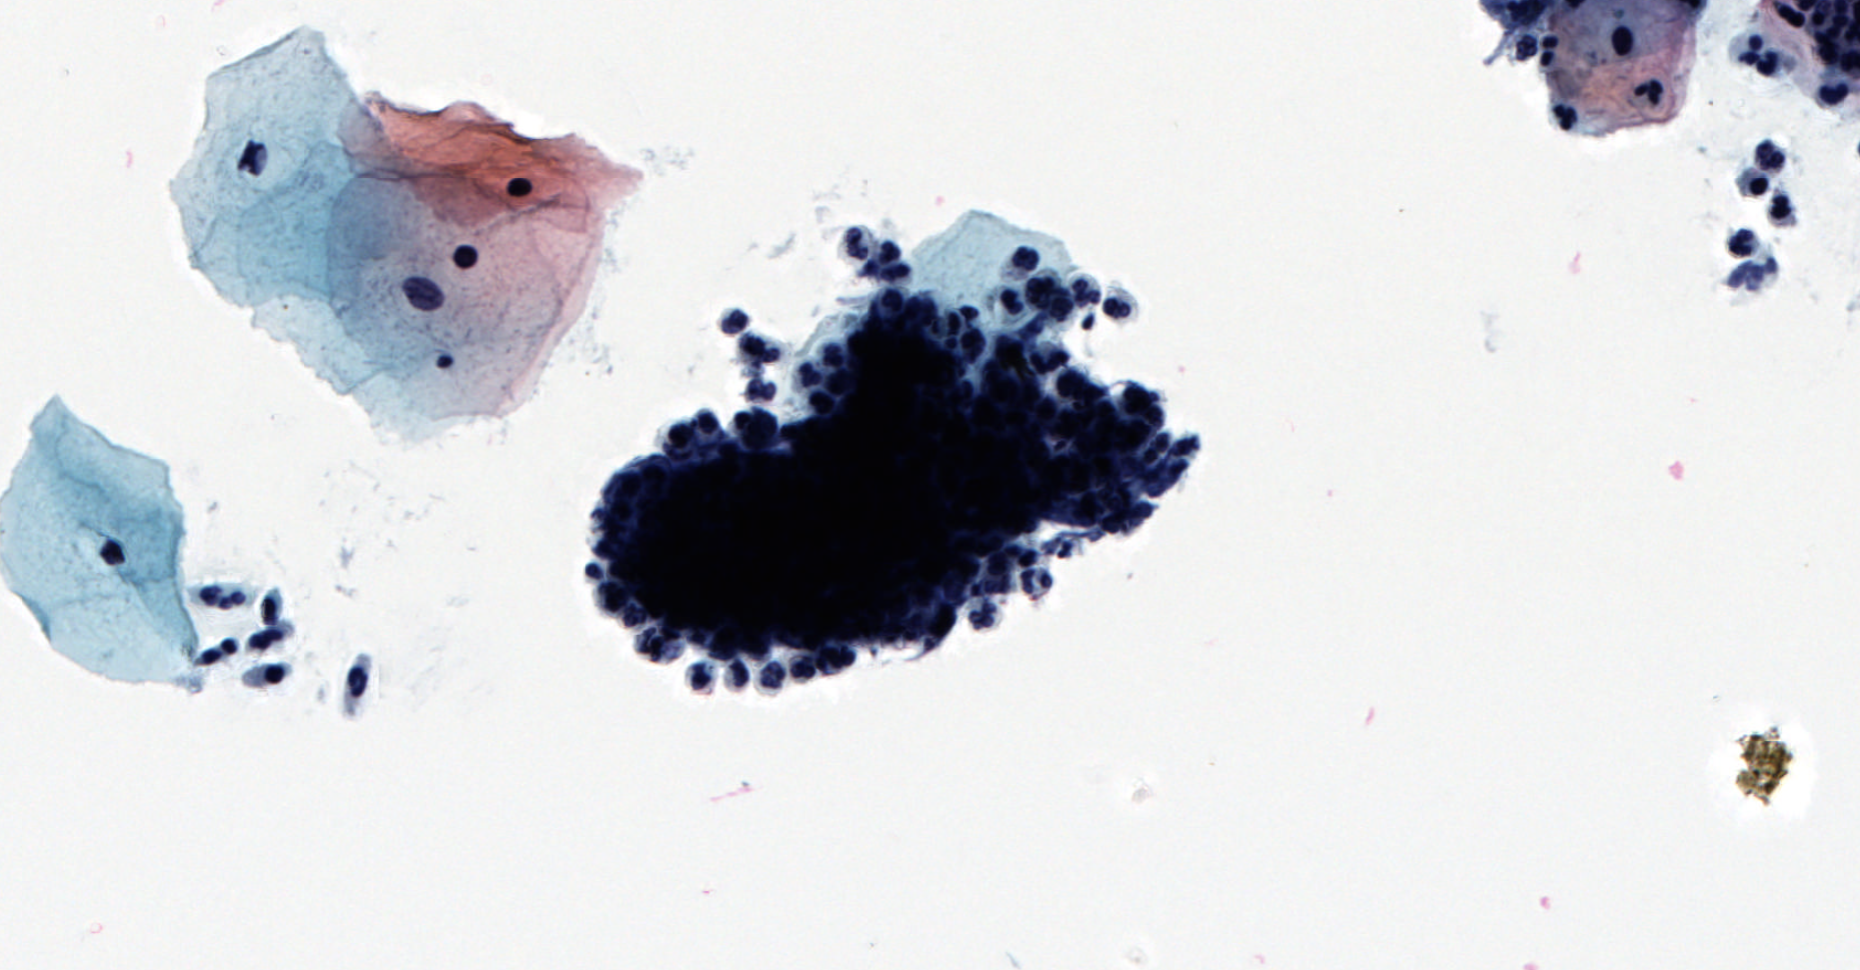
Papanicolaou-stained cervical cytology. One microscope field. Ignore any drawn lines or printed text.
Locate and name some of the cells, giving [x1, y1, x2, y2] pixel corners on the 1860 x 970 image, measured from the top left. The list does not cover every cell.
- [0, 405, 253, 746]: superficial squamous cell(s)
- [569, 200, 1211, 739]: neutrophil(s)